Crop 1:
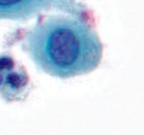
Gynecologic cytology (Pap test).
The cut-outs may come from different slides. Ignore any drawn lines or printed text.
Seen here: squamous metaplasia (category: non-neoplastic finding).
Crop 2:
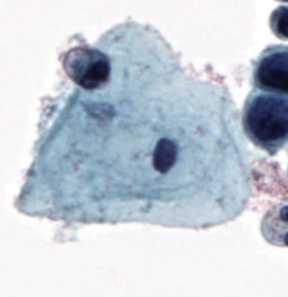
This shows superficial squamous cell(s).
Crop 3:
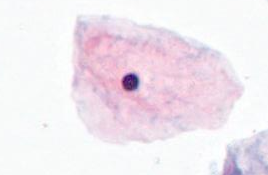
Seen here: superficial squamous cell(s) (category: normal cellular component).
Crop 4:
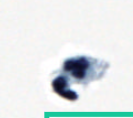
This shows polymorphonuclear neutrophil(s).